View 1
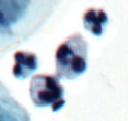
Pap test, light microscopy.
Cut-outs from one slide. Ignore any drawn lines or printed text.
{"finding": "neutrophil(s)"}
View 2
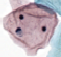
{"finding": "superficial squamous cell(s)", "category": "normal cellular component"}
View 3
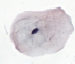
{"finding": "superficial squamous cell(s)", "category": "normal cellular component"}